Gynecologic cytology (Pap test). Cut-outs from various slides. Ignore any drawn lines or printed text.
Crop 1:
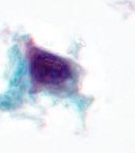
Interpretation: squamous cell carcinoma.
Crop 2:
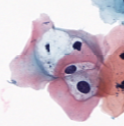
The finding here is low-grade squamous intraepithelial lesion (LSIL).
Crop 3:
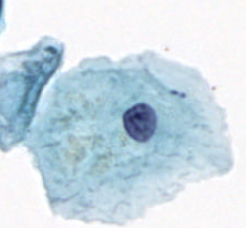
Intermediate squamous cell(s). Category: normal cellular component.
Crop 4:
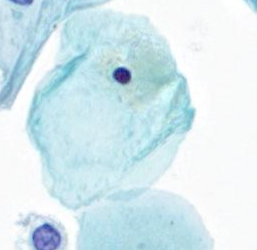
Interpretation: superficial squamous cell(s).
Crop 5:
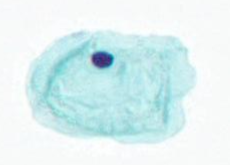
Superficial squamous cell(s). Category: normal cellular component.
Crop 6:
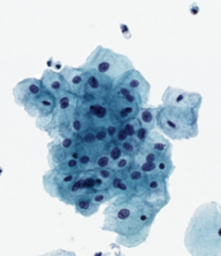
Seen here: intermediate squamous cell(s) (category: normal cellular component).
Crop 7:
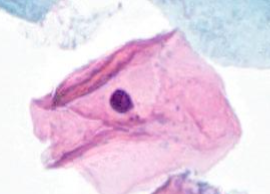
Superficial squamous cell(s). Category: normal cellular component.
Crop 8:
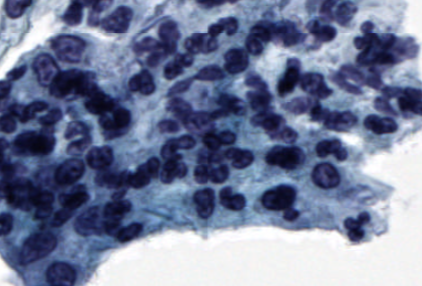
Interpretation: neutrophil(s).